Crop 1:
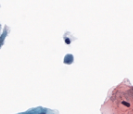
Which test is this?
Gynecologic cytology (Pap test).
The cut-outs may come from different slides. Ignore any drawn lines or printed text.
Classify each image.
Trichomonas vaginalis.
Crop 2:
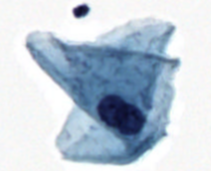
Read as atypical squamous cells of undetermined significance (ASC-US).
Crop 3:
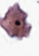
Superficial squamous cell(s). Category: normal cellular component.
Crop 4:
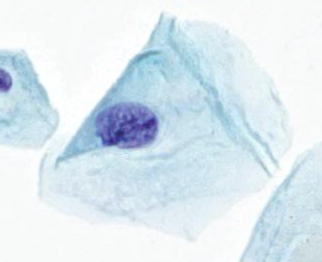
Read as atypical squamous cells of undetermined significance (ASC-US).
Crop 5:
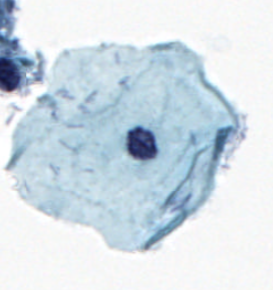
Intermediate squamous cell(s). Category: normal cellular component.